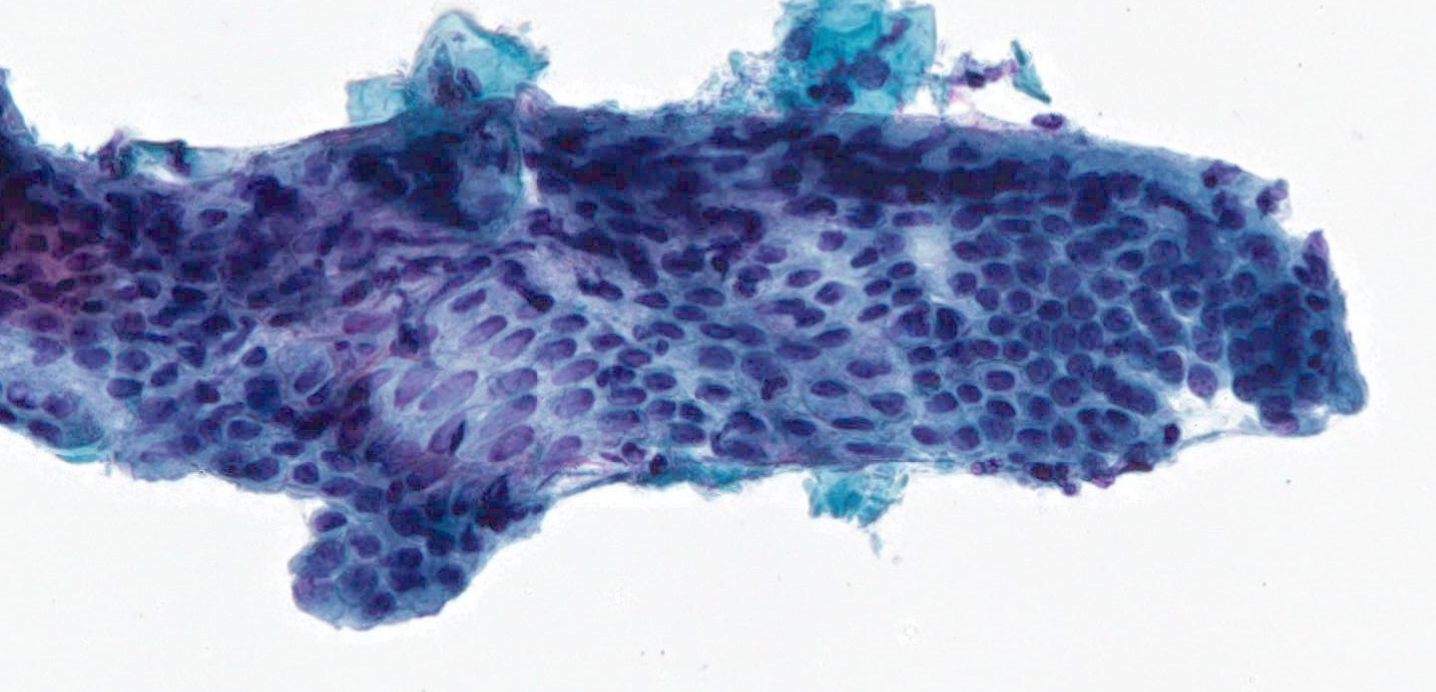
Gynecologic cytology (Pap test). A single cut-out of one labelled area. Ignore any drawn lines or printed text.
Finding: endocervical glandular cell(s)
Category: normal cellular component